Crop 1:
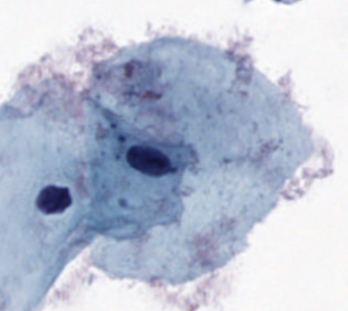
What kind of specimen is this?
Papanicolaou-stained cervical cytology.
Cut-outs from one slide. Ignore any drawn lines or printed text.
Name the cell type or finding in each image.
Interpretation: intermediate squamous cell(s).
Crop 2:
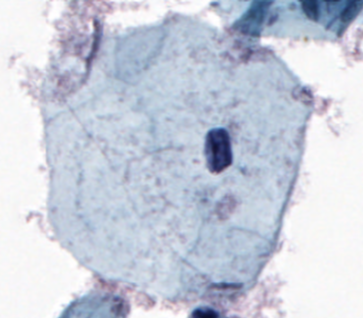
Intermediate squamous cell(s). Category: normal cellular component.
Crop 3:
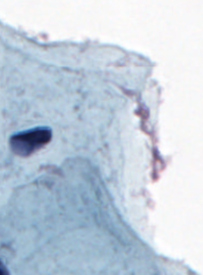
This shows intermediate squamous cell(s).
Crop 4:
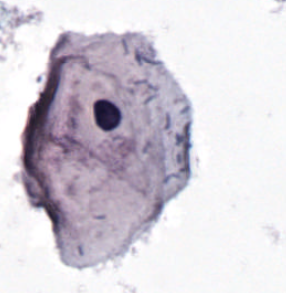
This shows intermediate squamous cell(s).
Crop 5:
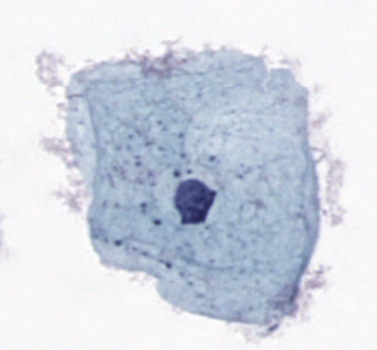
Intermediate squamous cell(s). Category: normal cellular component.
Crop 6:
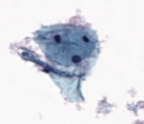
Read as intermediate squamous cell(s).